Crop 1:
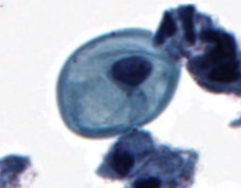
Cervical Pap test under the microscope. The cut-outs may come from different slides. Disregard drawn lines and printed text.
Finding: squamous metaplasia
Category: non-neoplastic finding
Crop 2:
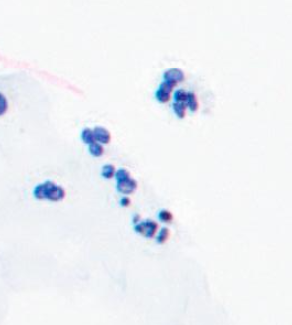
Finding: polymorphonuclear neutrophil(s)
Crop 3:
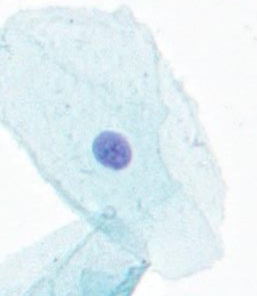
Finding: intermediate squamous cell(s)
Category: normal cellular component
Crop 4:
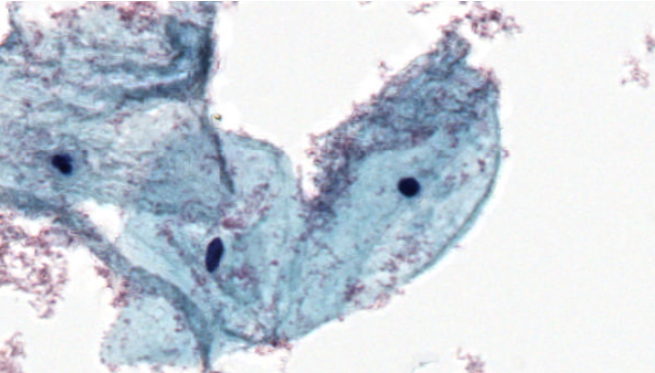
Finding: superficial squamous cell(s)
Category: normal cellular component
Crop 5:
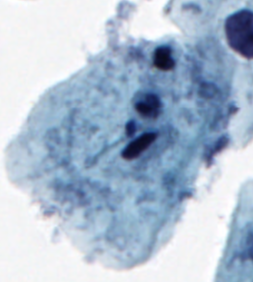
Finding: superficial squamous cell(s)
Category: normal cellular component
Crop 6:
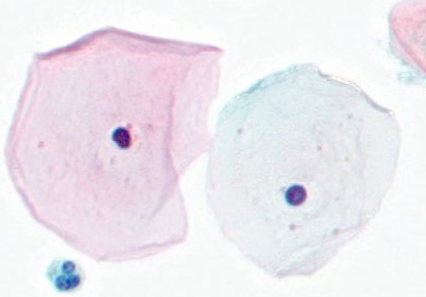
Finding: superficial squamous cell(s)
Category: normal cellular component